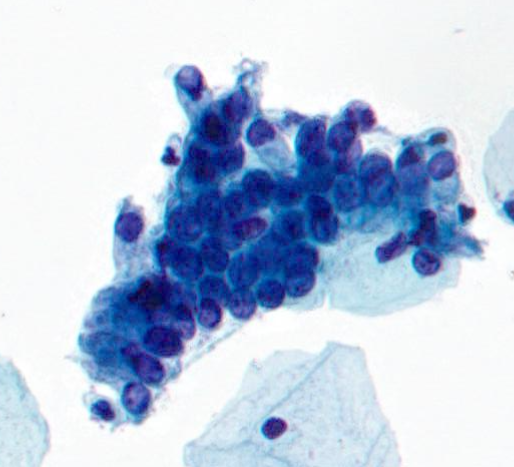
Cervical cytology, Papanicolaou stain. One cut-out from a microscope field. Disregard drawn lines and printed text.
{"finding": "endocervical cell(s)", "category": "normal cellular component"}